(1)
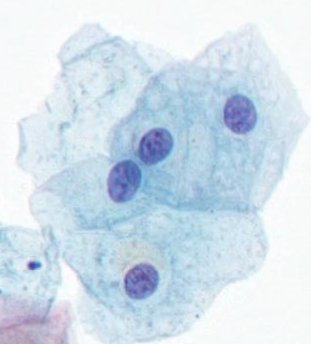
Cervical cytology, Papanicolaou stain.
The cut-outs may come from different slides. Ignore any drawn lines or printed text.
The finding here is intermediate squamous cell(s).
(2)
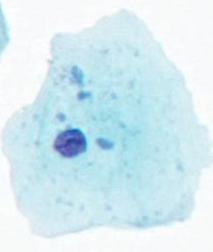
This shows intermediate squamous cell(s).
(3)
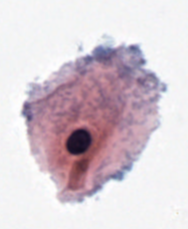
This shows superficial squamous cell(s).